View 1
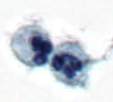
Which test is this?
Pap test, light microscopy.
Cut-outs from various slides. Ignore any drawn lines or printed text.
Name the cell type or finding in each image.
Interpretation: neutrophil(s).
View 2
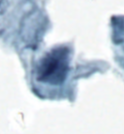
Seen here: Trichomonas vaginalis (category: organism).
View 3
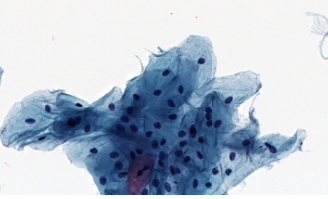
Seen here: intermediate squamous cell(s) (category: normal cellular component).
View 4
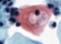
The finding here is atypical squamous cells of undetermined significance (ASC-US).
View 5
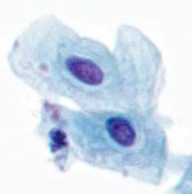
Seen here: parabasal cell(s) (category: normal cellular component).